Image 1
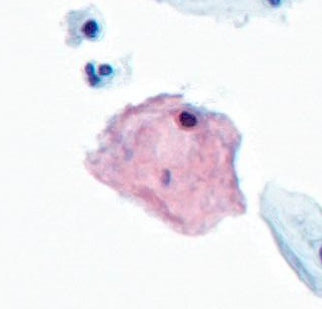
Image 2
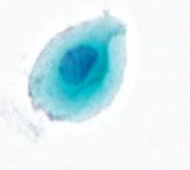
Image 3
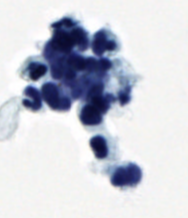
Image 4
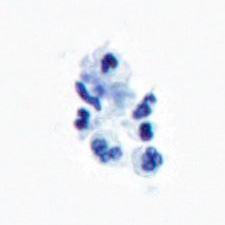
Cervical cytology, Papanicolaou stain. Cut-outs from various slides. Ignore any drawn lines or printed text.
Image 1: superficial squamous cell(s)
Image 2: squamous metaplasia
Image 3: polymorphonuclear neutrophil(s)
Image 4: polymorphonuclear neutrophil(s)